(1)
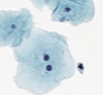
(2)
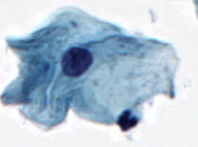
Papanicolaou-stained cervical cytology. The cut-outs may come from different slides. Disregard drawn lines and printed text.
Image 1: superficial squamous cell(s)
Image 2: intermediate squamous cell(s)